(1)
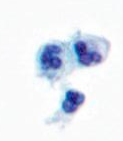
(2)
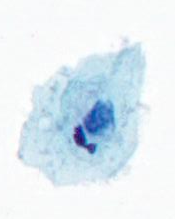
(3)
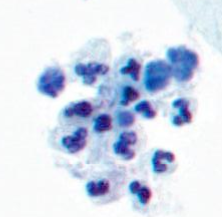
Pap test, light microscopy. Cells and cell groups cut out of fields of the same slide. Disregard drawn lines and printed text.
{"image_1": "neutrophil(s)", "image_2": "intermediate squamous cell(s)", "image_3": "neutrophil(s)"}